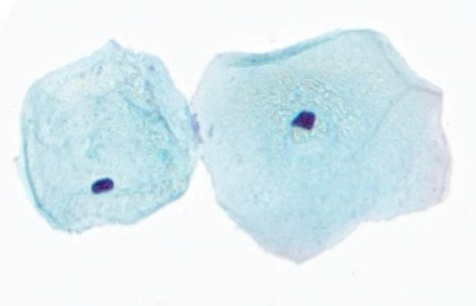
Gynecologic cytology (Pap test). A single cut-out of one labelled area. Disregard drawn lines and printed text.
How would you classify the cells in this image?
Superficial squamous cell(s).